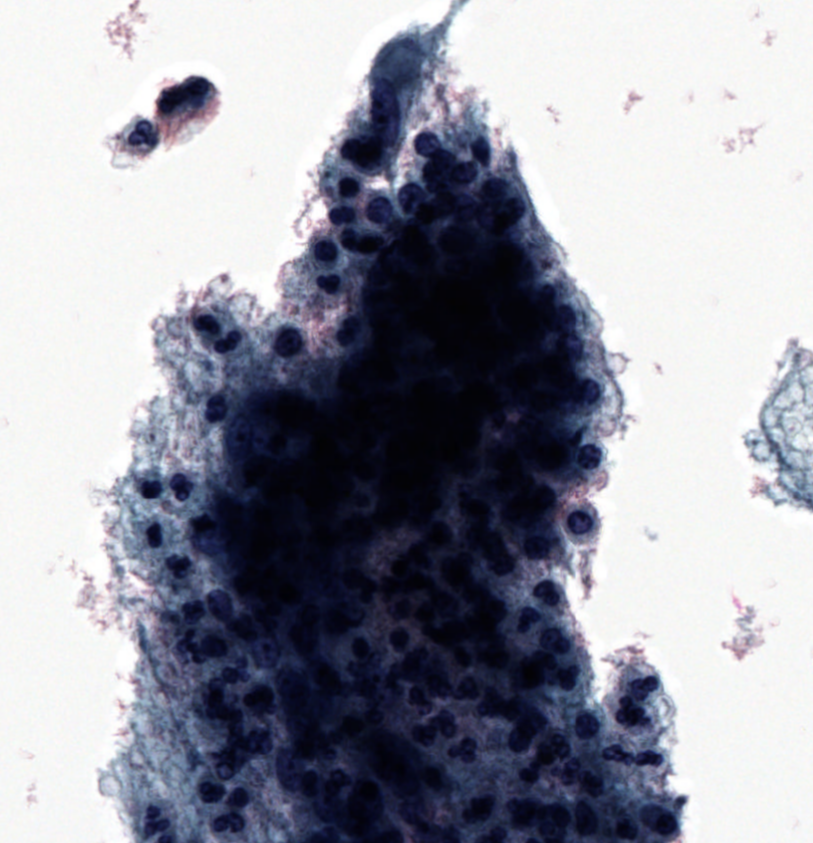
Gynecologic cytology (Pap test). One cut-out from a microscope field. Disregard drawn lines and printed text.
Finding: neutrophil(s)